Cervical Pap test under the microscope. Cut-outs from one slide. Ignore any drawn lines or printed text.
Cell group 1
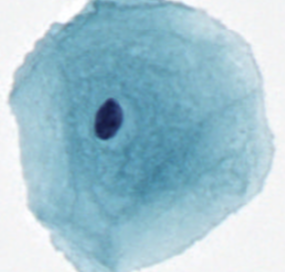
Seen here: intermediate squamous cell(s) (category: normal cellular component).
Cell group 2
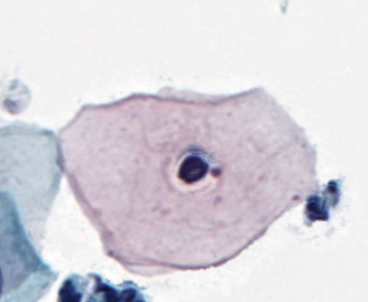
Interpretation: superficial squamous cell(s).
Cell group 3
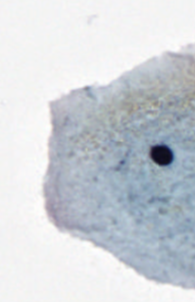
Read as superficial squamous cell(s).